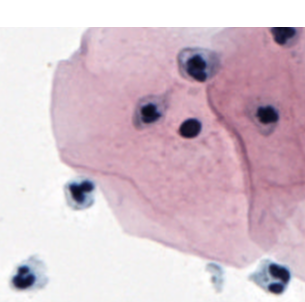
Cervical Pap test under the microscope.
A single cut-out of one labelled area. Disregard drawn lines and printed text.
Superficial squamous cell(s).